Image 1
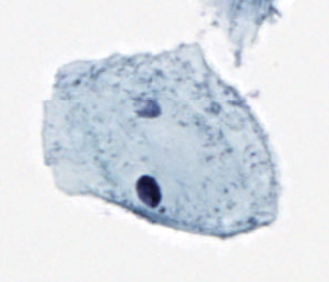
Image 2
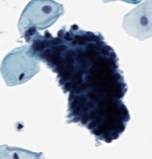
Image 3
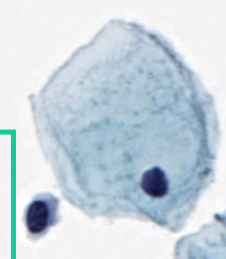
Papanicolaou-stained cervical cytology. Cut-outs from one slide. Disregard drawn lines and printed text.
Image 1: superficial squamous cell(s)
Image 2: endocervical cell(s)
Image 3: intermediate squamous cell(s)